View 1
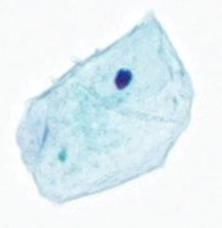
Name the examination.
Papanicolaou-stained cervical cytology.
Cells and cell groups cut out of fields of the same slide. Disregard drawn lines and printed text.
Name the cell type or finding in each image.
Interpretation: intermediate squamous cell(s).
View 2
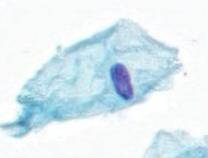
Interpretation: intermediate squamous cell(s).